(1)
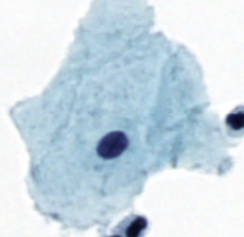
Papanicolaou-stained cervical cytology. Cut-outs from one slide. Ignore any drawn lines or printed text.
Intermediate squamous cell(s).
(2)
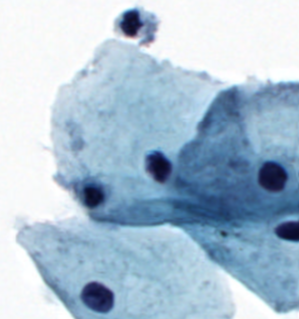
Superficial squamous cell(s).
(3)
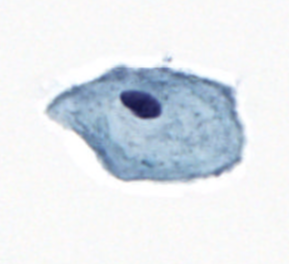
The finding here is intermediate squamous cell(s).
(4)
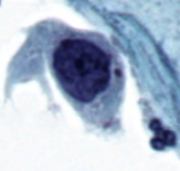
This shows high-grade squamous intraepithelial lesion (HSIL).